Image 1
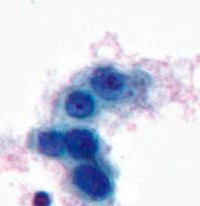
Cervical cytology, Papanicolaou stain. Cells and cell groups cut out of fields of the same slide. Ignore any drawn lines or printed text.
Finding: high-grade squamous intraepithelial lesion (HSIL)
Category: epithelial cell abnormality, squamous
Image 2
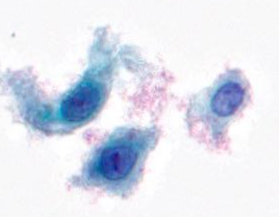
Finding: high-grade squamous intraepithelial lesion (HSIL)
Category: epithelial cell abnormality, squamous
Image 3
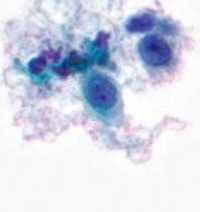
Finding: high-grade squamous intraepithelial lesion (HSIL)
Category: epithelial cell abnormality, squamous